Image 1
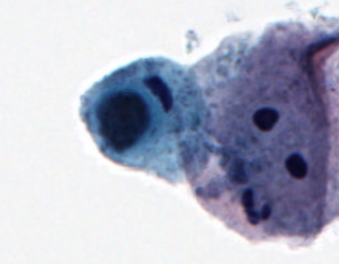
Cervical cytology, Papanicolaou stain.
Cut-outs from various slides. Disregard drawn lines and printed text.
Seen here: atypical squamous cells of undetermined significance (ASC-US) (category: epithelial cell abnormality, squamous).
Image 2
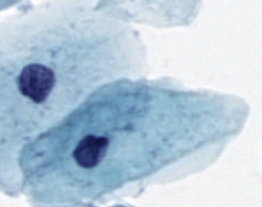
This shows intermediate squamous cell(s).
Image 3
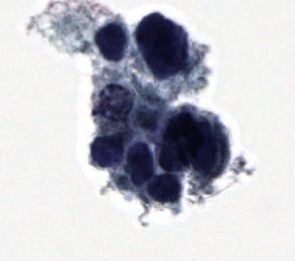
Squamous cell carcinoma. Category: epithelial cell abnormality, squamous.
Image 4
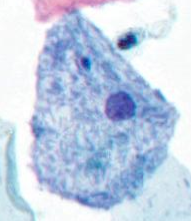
This shows Gardnerella vaginalis.
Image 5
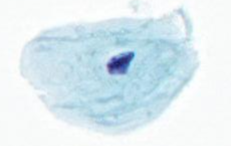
Intermediate squamous cell(s).